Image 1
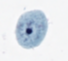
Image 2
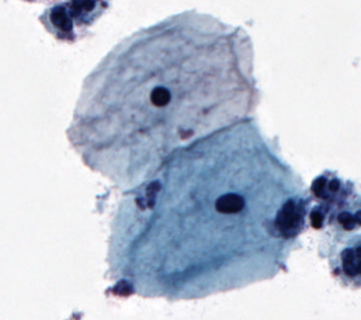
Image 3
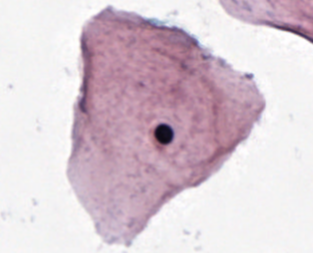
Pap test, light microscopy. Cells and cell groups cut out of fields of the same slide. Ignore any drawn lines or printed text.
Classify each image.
Image 1: squamous metaplasia
Image 2: superficial squamous cell(s)
Image 3: superficial squamous cell(s)